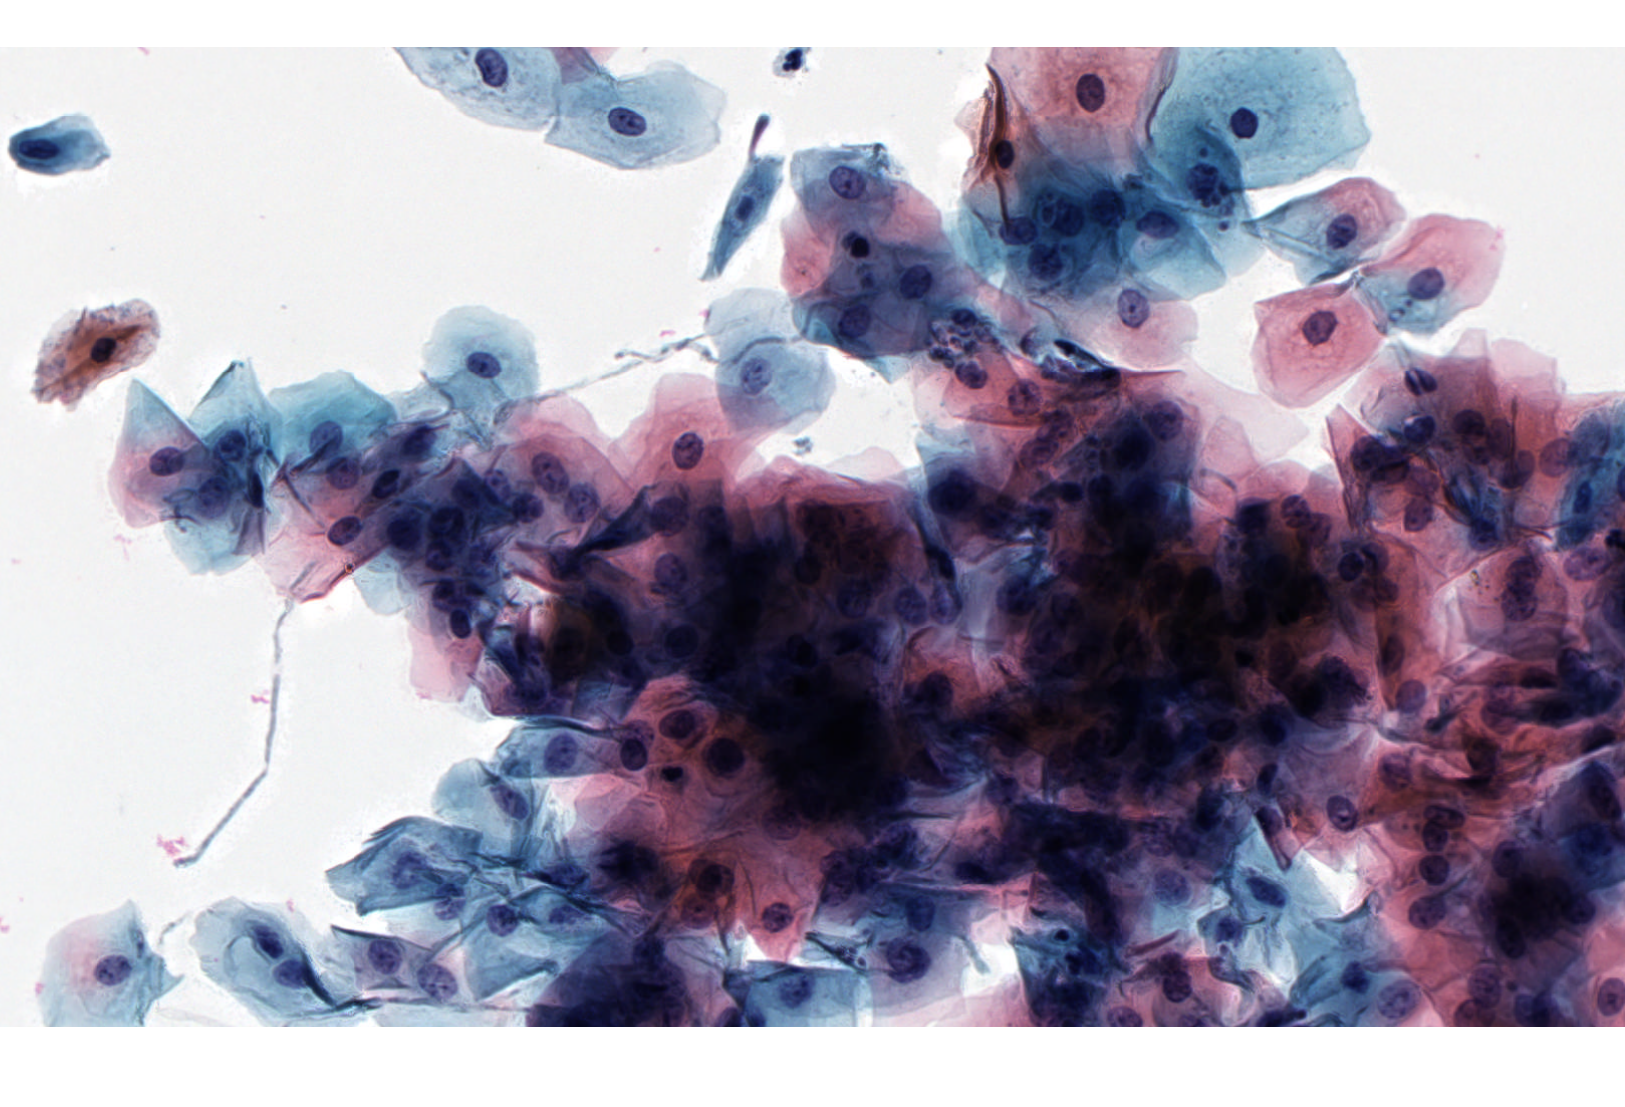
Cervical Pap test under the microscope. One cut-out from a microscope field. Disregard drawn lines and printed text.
Finding: Candida spp.
Category: organism